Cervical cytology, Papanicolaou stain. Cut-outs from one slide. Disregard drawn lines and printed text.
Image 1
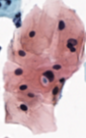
Finding: superficial squamous cell(s)
Category: normal cellular component
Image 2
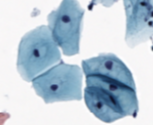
Finding: intermediate squamous cell(s)
Category: normal cellular component
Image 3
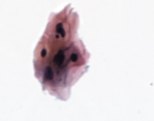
Finding: superficial squamous cell(s)
Category: normal cellular component
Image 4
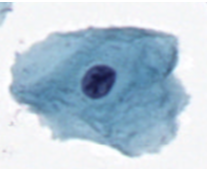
Finding: intermediate squamous cell(s)
Category: normal cellular component
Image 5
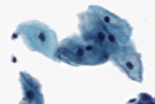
Finding: intermediate squamous cell(s)
Category: normal cellular component
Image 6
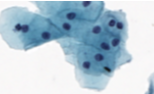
Finding: intermediate squamous cell(s)
Category: normal cellular component